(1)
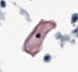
Papanicolaou-stained cervical cytology.
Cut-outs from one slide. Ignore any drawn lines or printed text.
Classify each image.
Read as superficial squamous cell(s).
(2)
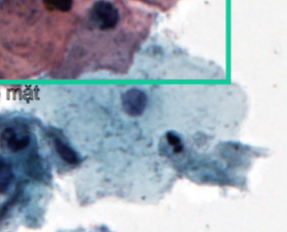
This shows intermediate squamous cell(s).
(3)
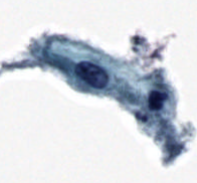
Read as intermediate squamous cell(s).
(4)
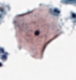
Superficial squamous cell(s). Category: normal cellular component.